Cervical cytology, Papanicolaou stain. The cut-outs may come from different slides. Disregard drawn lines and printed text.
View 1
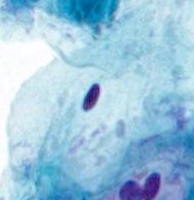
The finding here is superficial squamous cell(s).
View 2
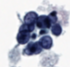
Interpretation: endometrial cells.
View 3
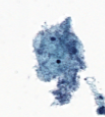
Interpretation: Gardnerella vaginalis.
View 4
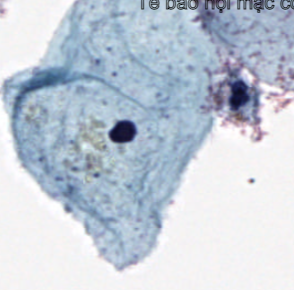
Seen here: intermediate squamous cell(s) (category: normal cellular component).
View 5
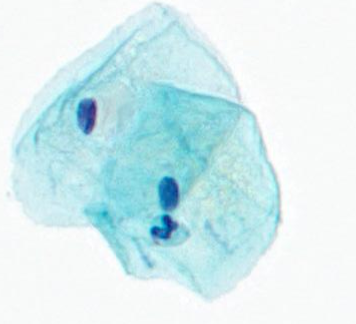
The finding here is intermediate squamous cell(s).